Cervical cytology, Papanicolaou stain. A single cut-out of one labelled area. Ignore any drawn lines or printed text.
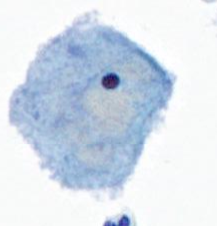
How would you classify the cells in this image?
Read as Gardnerella vaginalis (shift in flora suggestive of bacterial vaginosis).